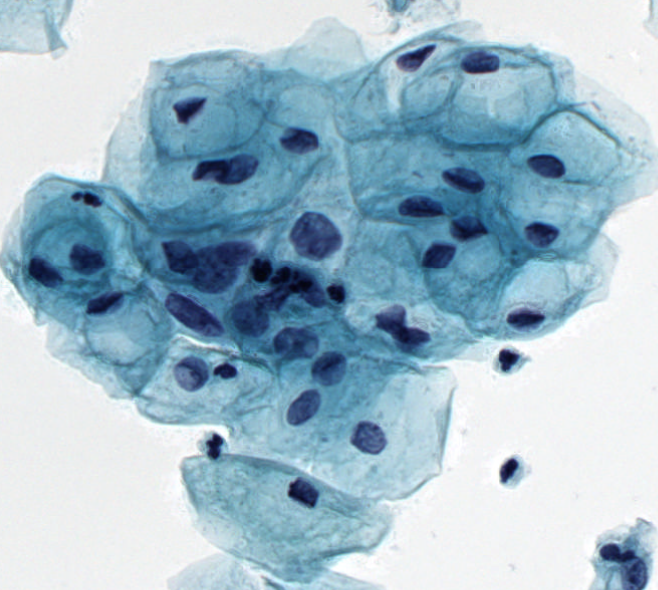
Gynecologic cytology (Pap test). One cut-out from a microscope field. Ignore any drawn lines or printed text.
This shows intermediate squamous cell(s).